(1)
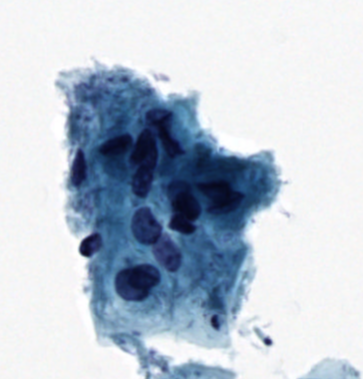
Pap test, light microscopy.
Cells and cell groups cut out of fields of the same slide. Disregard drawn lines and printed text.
Read as squamous metaplasia.
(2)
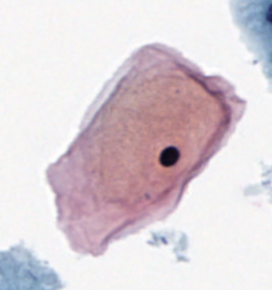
Interpretation: superficial squamous cell(s).
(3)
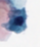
This shows squamous metaplasia.
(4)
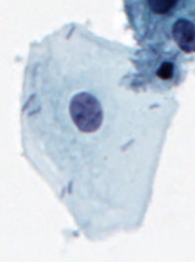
Seen here: intermediate squamous cell(s) (category: normal cellular component).
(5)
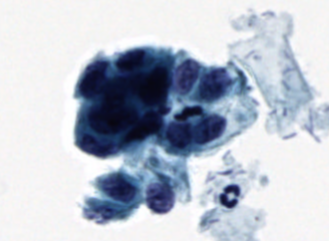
Interpretation: endocervical glandular cell(s).
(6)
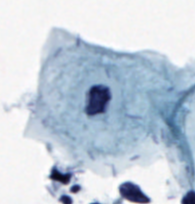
Intermediate squamous cell(s).
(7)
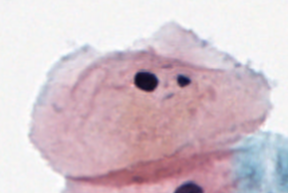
Superficial squamous cell(s).
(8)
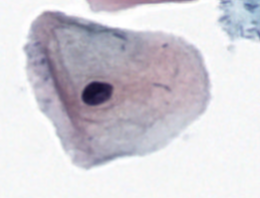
This shows superficial squamous cell(s).